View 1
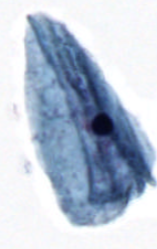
Pap test, light microscopy.
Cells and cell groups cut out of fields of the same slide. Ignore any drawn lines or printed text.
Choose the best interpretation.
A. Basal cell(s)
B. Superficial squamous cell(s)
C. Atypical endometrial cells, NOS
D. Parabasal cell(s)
B. Superficial squamous cell(s)
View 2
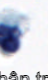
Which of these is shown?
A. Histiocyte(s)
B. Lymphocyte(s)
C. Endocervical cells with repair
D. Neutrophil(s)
D. Neutrophil(s)